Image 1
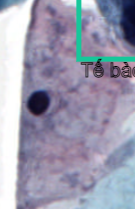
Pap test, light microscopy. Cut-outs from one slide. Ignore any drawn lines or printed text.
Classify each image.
Seen here: superficial squamous cell(s) (category: normal cellular component).
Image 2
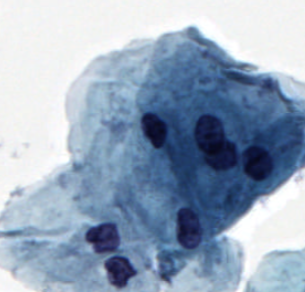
This shows intermediate squamous cell(s).
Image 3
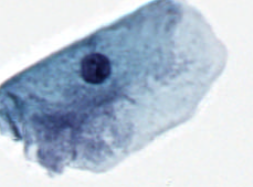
Interpretation: Gardnerella vaginalis (shift in flora suggestive of bacterial vaginosis).
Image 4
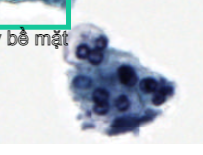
Interpretation: endocervical cell(s).
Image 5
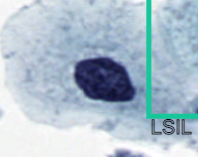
Read as LSIL.
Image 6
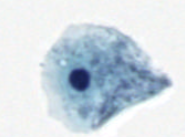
Superficial squamous cell(s). Category: normal cellular component.